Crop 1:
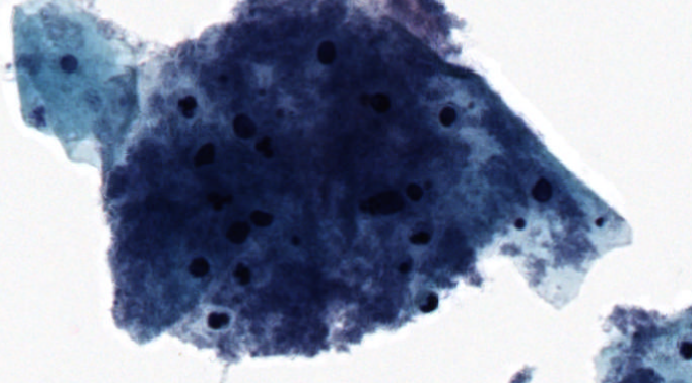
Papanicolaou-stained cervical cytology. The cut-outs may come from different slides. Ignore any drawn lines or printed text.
The finding here is Gardnerella vaginalis.
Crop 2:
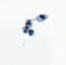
Read as neutrophil(s).